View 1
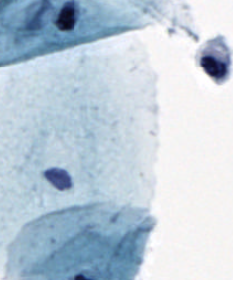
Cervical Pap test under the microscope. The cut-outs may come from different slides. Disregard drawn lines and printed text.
{"finding": "superficial squamous cell(s)", "category": "normal cellular component"}
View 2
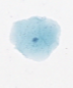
{"finding": "intermediate squamous cell(s)", "category": "normal cellular component"}
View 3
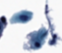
{"finding": "squamous metaplasia", "category": "non-neoplastic finding"}
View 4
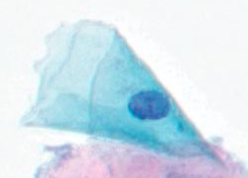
{"finding": "intermediate squamous cell(s)", "category": "normal cellular component"}
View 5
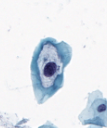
{"finding": "LSIL", "category": "epithelial cell abnormality, squamous"}
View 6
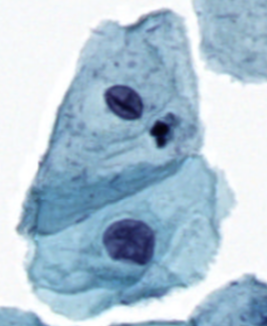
{"finding": "intermediate squamous cell(s)", "category": "normal cellular component"}
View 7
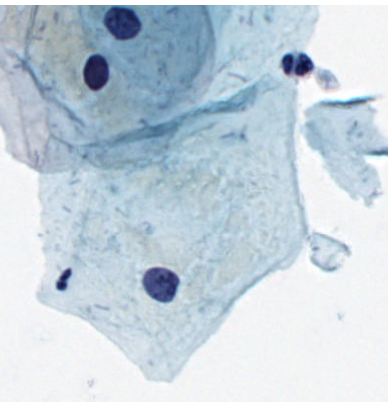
{"finding": "intermediate squamous cell(s)", "category": "normal cellular component"}
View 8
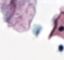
{"finding": "Trichomonas vaginalis", "category": "organism"}